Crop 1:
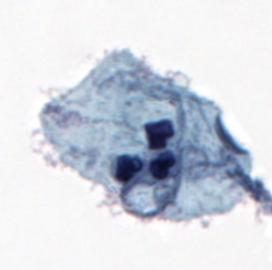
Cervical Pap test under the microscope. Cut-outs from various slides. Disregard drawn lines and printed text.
Intermediate squamous cell(s). Category: normal cellular component.
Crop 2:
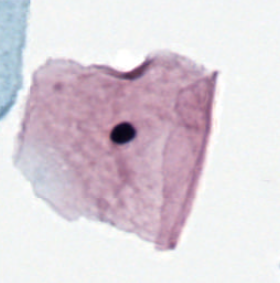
Interpretation: superficial squamous cell(s).
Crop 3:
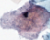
Shift in flora suggestive of bacterial vaginosis. Category: organism.
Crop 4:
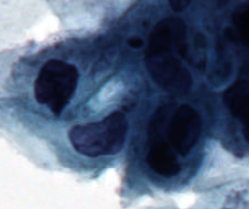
The finding here is HSIL.
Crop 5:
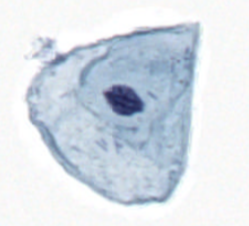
The finding here is intermediate squamous cell(s).